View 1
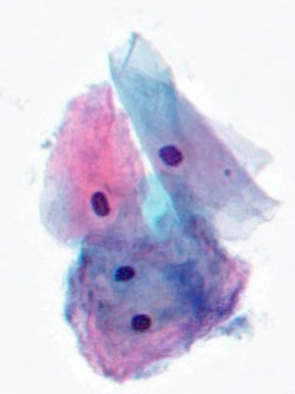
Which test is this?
Papanicolaou-stained cervical cytology.
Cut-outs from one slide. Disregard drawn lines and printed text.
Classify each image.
The finding here is superficial squamous cell(s).
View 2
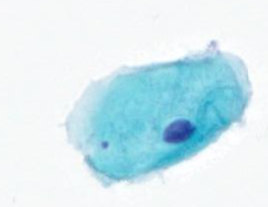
Intermediate squamous cell(s).
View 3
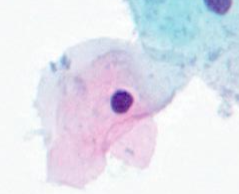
Superficial squamous cell(s).
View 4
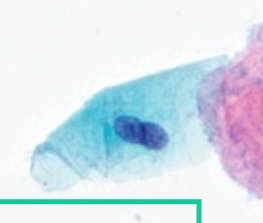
This shows intermediate squamous cell(s).
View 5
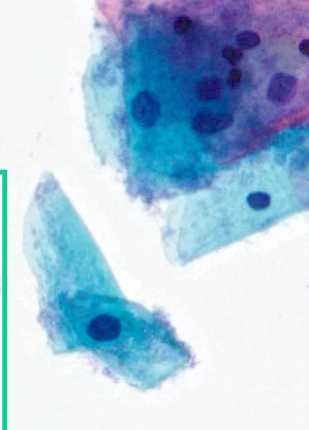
The finding here is ASC-US.
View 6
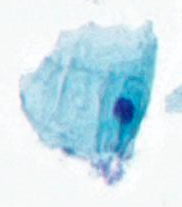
Interpretation: superficial squamous cell(s).
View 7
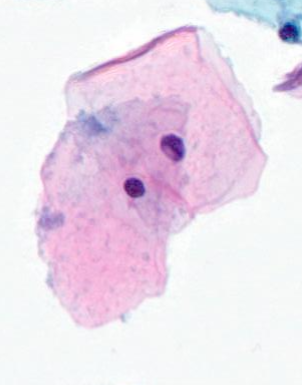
The finding here is superficial squamous cell(s).
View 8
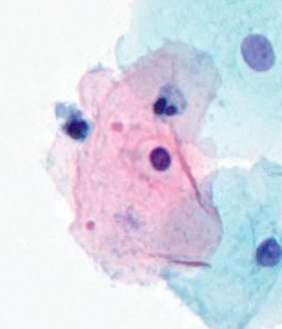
This shows superficial squamous cell(s).